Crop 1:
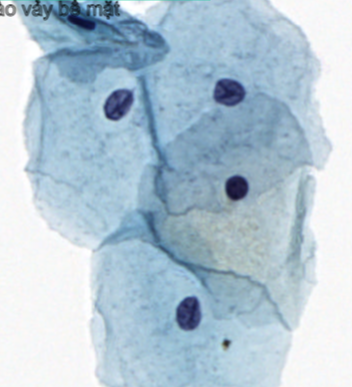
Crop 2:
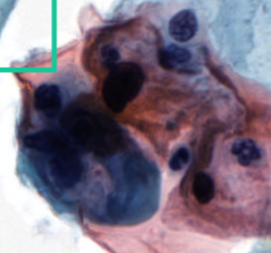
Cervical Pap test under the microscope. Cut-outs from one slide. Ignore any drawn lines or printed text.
Crop 1: intermediate squamous cell(s)
Crop 2: LSIL